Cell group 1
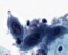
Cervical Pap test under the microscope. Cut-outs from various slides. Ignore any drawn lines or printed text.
Finding: high-grade squamous intraepithelial lesion (HSIL)
Category: epithelial cell abnormality, squamous
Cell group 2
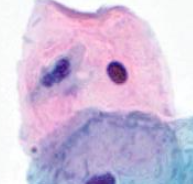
Finding: superficial squamous cell(s)
Category: normal cellular component
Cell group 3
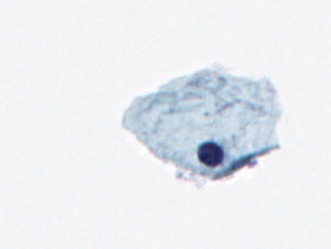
Finding: intermediate squamous cell(s)
Category: normal cellular component
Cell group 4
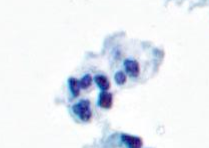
Finding: polymorphonuclear neutrophil(s)
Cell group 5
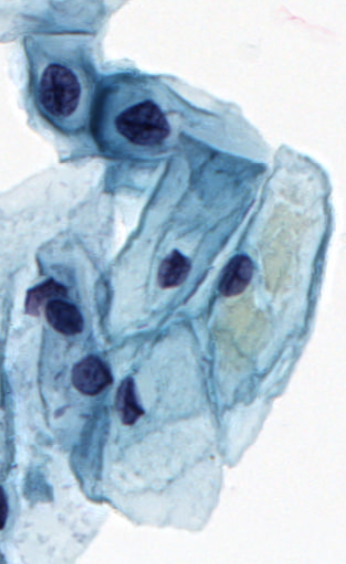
Finding: LSIL
Category: epithelial cell abnormality, squamous
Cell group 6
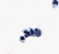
Finding: polymorphonuclear neutrophil(s)